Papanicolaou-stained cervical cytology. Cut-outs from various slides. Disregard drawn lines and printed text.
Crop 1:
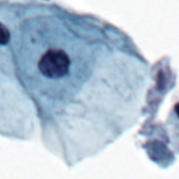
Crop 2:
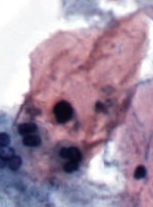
Crop 1: intermediate squamous cell(s)
Crop 2: superficial squamous cell(s)